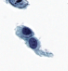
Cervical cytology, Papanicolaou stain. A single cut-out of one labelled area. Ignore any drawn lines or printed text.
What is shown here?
LSIL. Category: epithelial cell abnormality, squamous.